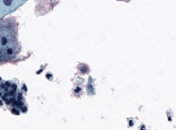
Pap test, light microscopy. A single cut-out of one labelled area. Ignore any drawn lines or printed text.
The finding here is Trichomonas vaginalis.